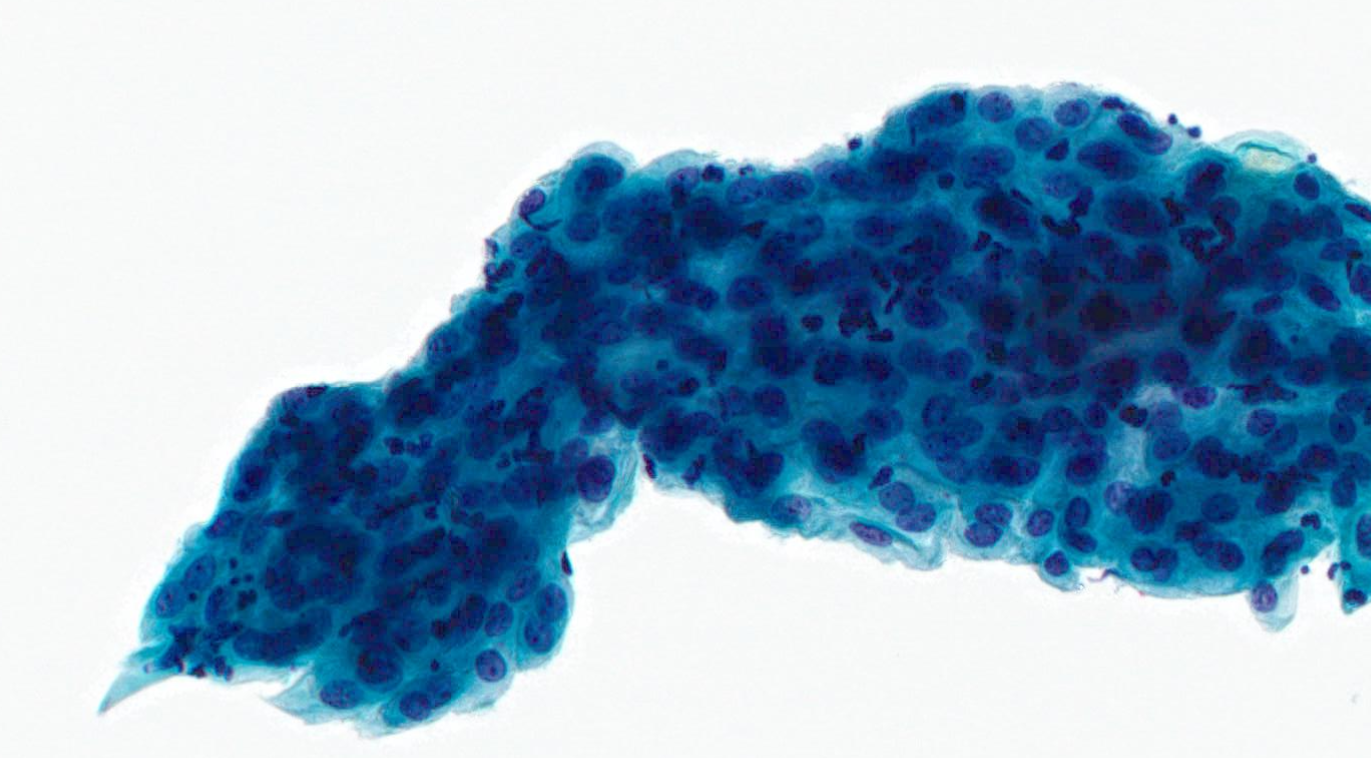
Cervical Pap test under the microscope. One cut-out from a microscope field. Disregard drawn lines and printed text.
Finding: squamous metaplasia
Category: non-neoplastic finding